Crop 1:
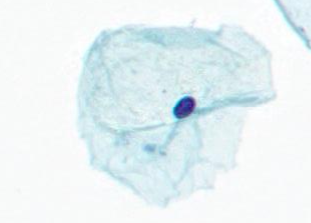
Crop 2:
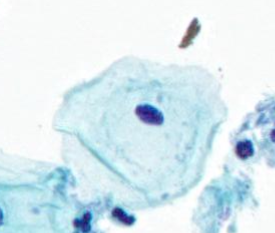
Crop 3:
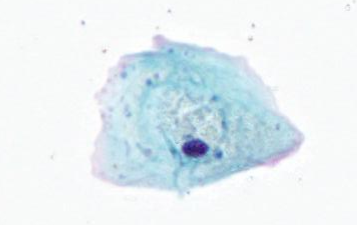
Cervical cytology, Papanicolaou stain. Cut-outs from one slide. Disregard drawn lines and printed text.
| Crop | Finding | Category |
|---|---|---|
| 1 | superficial squamous cell(s) | normal cellular component |
| 2 | ASC-US | epithelial cell abnormality, squamous |
| 3 | superficial squamous cell(s) | normal cellular component |